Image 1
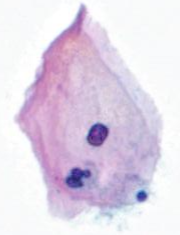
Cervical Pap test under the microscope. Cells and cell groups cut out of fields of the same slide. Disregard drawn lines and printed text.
The finding here is superficial squamous cell(s).
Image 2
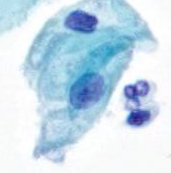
This shows intermediate squamous cell(s).
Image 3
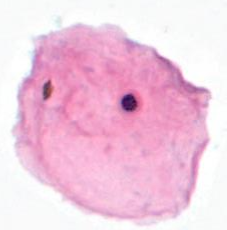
This shows superficial squamous cell(s).
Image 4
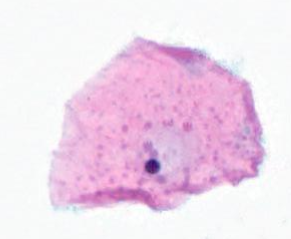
Seen here: superficial squamous cell(s) (category: normal cellular component).
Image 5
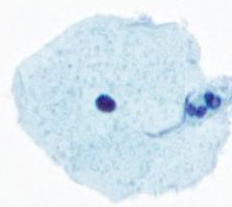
This shows superficial squamous cell(s).
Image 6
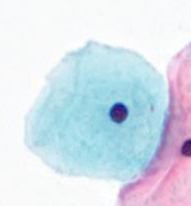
Interpretation: superficial squamous cell(s).
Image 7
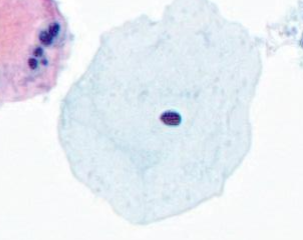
The finding here is superficial squamous cell(s).
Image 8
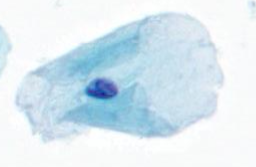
This shows intermediate squamous cell(s).